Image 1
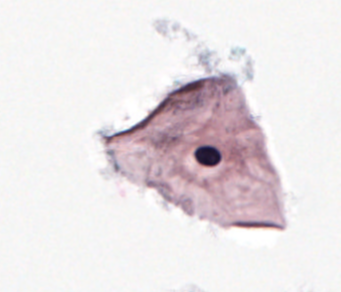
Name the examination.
Papanicolaou-stained cervical cytology.
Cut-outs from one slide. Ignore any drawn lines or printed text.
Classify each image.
Interpretation: superficial squamous cell(s).
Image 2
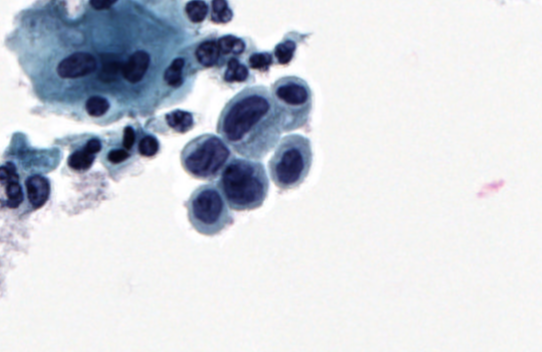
Seen here: high-grade squamous intraepithelial lesion (HSIL) (category: epithelial cell abnormality, squamous).
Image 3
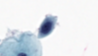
This shows high-grade squamous intraepithelial lesion (HSIL).
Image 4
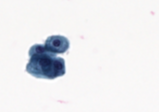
Parabasal cell(s). Category: normal cellular component.